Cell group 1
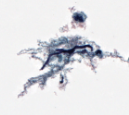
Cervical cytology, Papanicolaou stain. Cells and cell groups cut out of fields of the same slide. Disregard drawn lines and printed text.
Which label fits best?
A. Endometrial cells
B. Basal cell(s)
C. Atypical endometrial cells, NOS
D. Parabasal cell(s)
A. Endometrial cells
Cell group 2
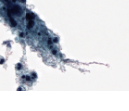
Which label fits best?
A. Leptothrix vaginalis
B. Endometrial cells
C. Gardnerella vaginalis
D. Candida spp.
D. Candida spp.